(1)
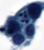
Pap test, light microscopy.
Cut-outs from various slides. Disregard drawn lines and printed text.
ASC-H. Category: epithelial cell abnormality, squamous.
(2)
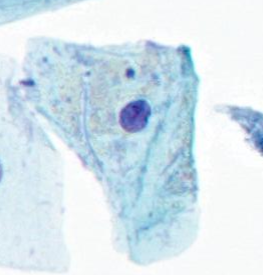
Read as ASC-US.
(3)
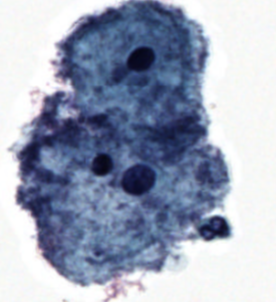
Read as Gardnerella vaginalis.